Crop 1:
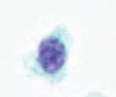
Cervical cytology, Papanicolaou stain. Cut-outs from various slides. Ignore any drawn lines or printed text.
Interpretation: histiocyte(s).
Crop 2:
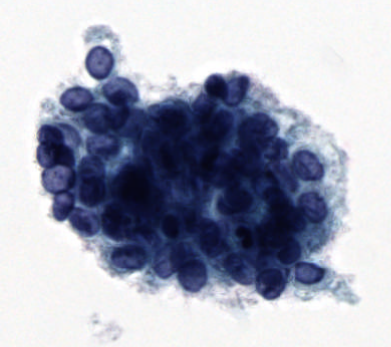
The finding here is endometrial cells.
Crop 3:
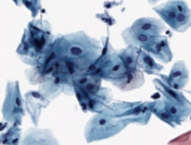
The finding here is fungal organisms morphologically consistent with Candida spp.